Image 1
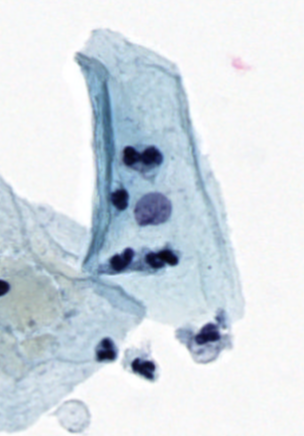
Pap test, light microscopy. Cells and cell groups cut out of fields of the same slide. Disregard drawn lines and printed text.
The finding here is intermediate squamous cell(s).
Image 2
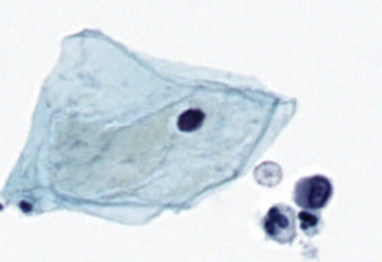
Superficial squamous cell(s). Category: normal cellular component.
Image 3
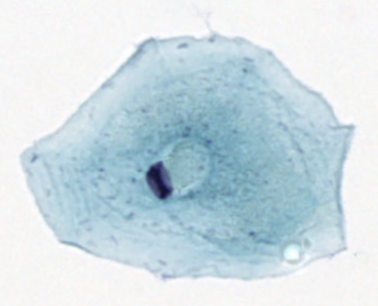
Intermediate squamous cell(s). Category: normal cellular component.
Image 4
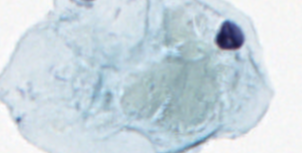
Interpretation: intermediate squamous cell(s).